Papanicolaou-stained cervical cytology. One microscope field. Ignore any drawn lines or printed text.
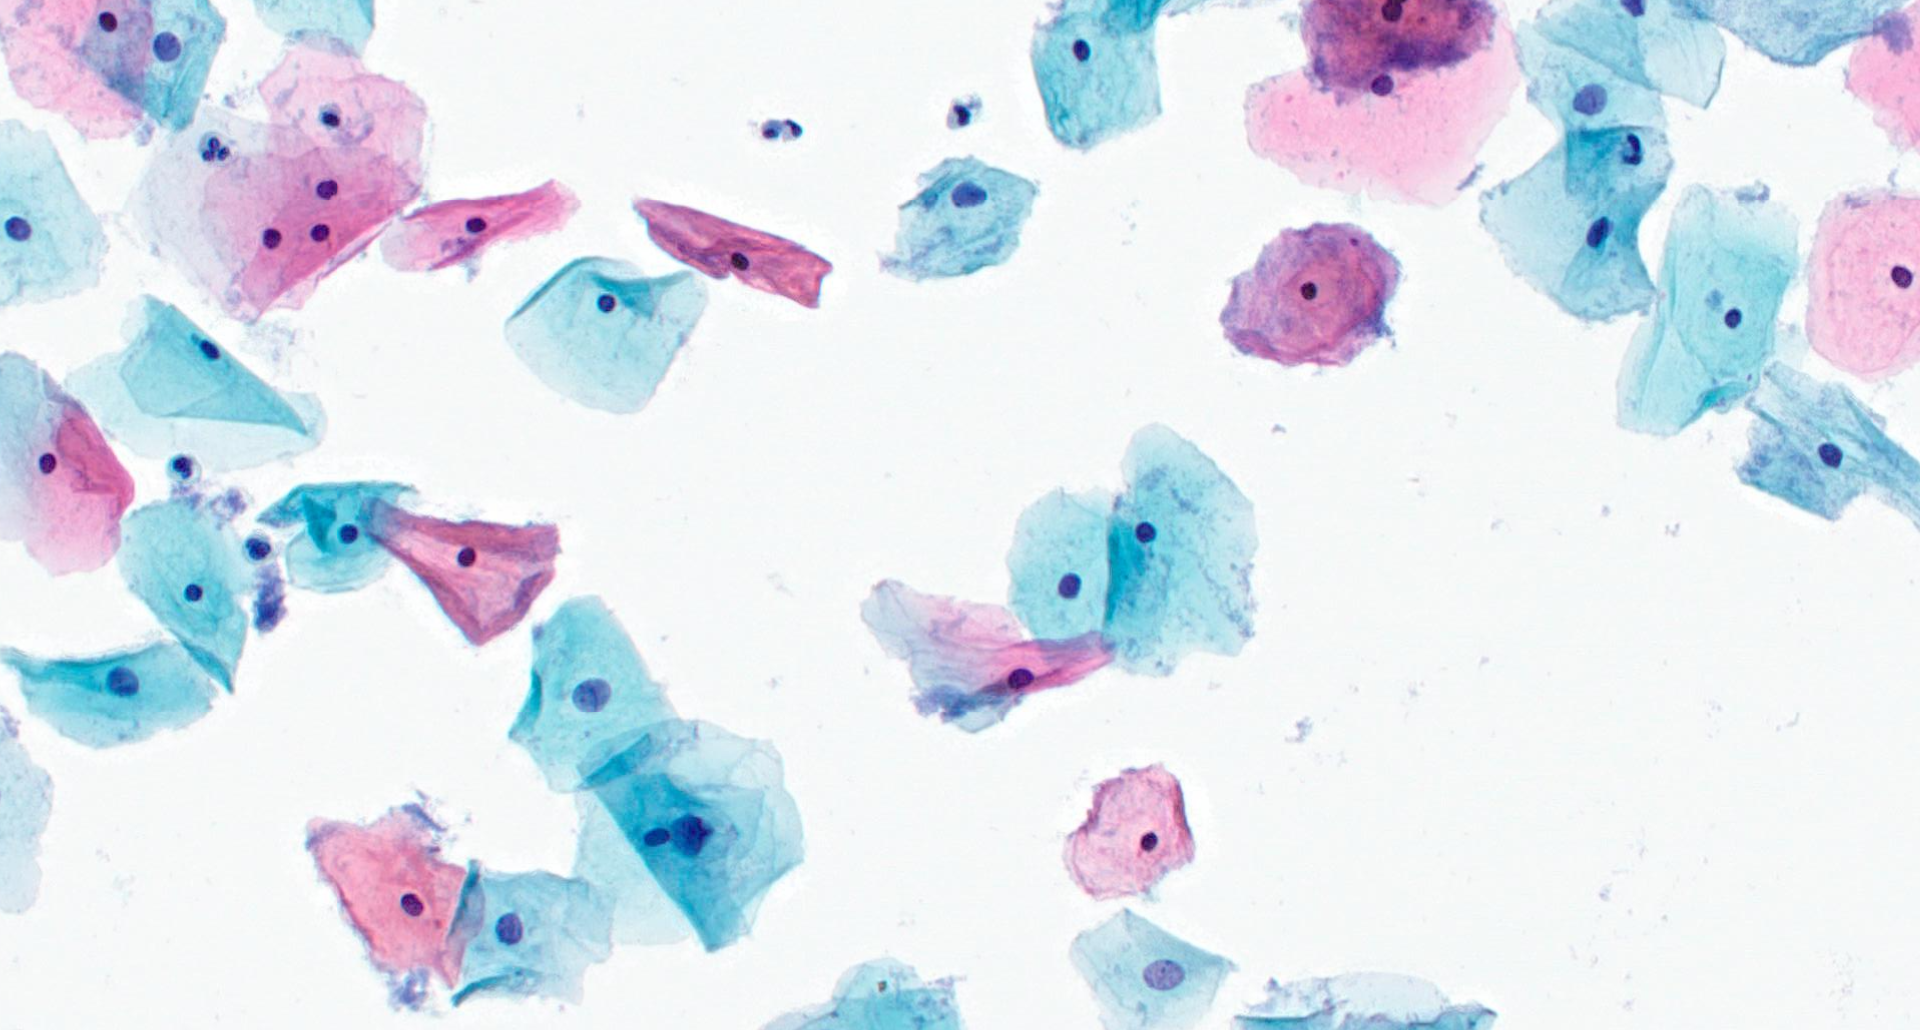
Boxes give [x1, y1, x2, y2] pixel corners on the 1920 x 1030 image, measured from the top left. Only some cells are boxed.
- [0, 618, 259, 794]: intermediate squamous cell(s)
- [108, 36, 844, 442]: superficial squamous cell(s)
- [295, 791, 487, 1010]: superficial squamous cell(s)
- [438, 859, 638, 1030]: intermediate squamous cell(s)
- [512, 550, 846, 979]: intermediate squamous cell(s)
- [862, 421, 1293, 749]: superficial squamous cell(s)
- [864, 126, 1060, 327]: intermediate squamous cell(s)
- [1026, 733, 1252, 943]: superficial squamous cell(s)
- [1211, 203, 1405, 385]: superficial squamous cell(s)
- [1478, 99, 1920, 539]: superficial squamous cell(s)